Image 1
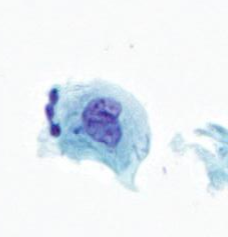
Papanicolaou-stained cervical cytology.
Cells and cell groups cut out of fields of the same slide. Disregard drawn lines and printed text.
Read as LSIL.
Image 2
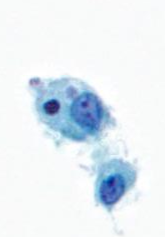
This shows parabasal cell(s).
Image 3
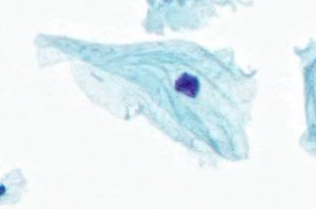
Seen here: superficial squamous cell(s) (category: normal cellular component).